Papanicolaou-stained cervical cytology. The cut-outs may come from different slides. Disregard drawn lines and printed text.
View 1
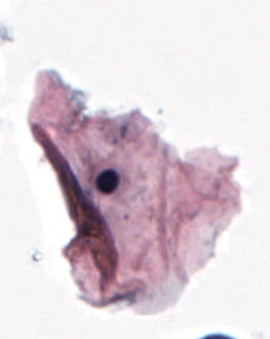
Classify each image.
This shows superficial squamous cell(s).
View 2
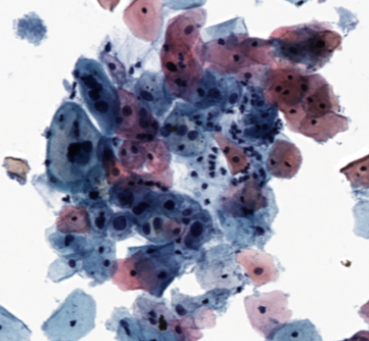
Low-grade squamous intraepithelial lesion (LSIL). Category: epithelial cell abnormality, squamous.
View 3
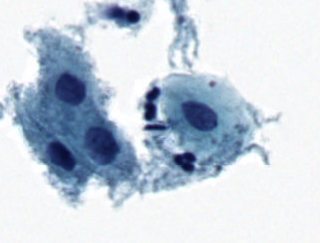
Read as parabasal cell(s).
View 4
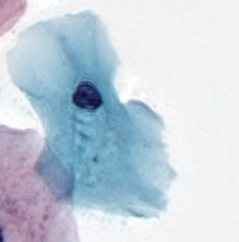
Seen here: intermediate squamous cell(s) (category: normal cellular component).
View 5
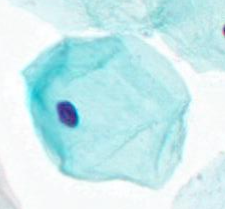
This shows superficial squamous cell(s).
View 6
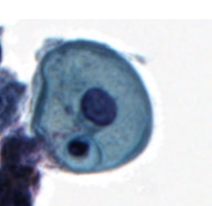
ASC-US. Category: epithelial cell abnormality, squamous.
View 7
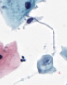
Seen here: Candida spp. (category: organism).
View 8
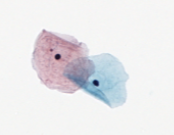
Superficial squamous cell(s). Category: normal cellular component.